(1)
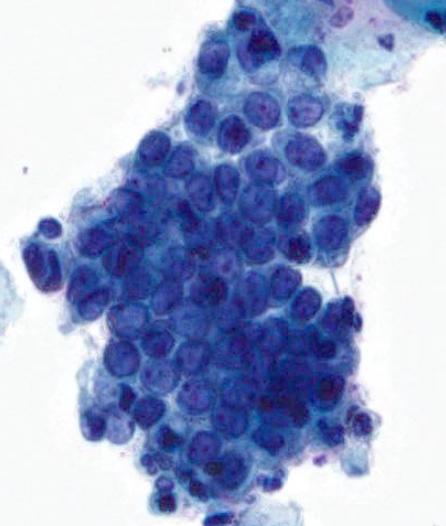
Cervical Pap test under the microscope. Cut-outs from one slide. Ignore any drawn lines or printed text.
Finding: endocervical cell(s)
Category: normal cellular component
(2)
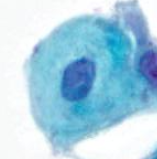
Finding: atypical squamous cells, cannot exclude HSIL (ASC-H)
Category: epithelial cell abnormality, squamous
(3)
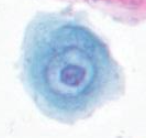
Finding: squamous cell(s) with a perinuclear halo
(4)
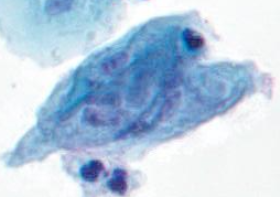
Finding: Trichomonas vaginalis
Category: organism